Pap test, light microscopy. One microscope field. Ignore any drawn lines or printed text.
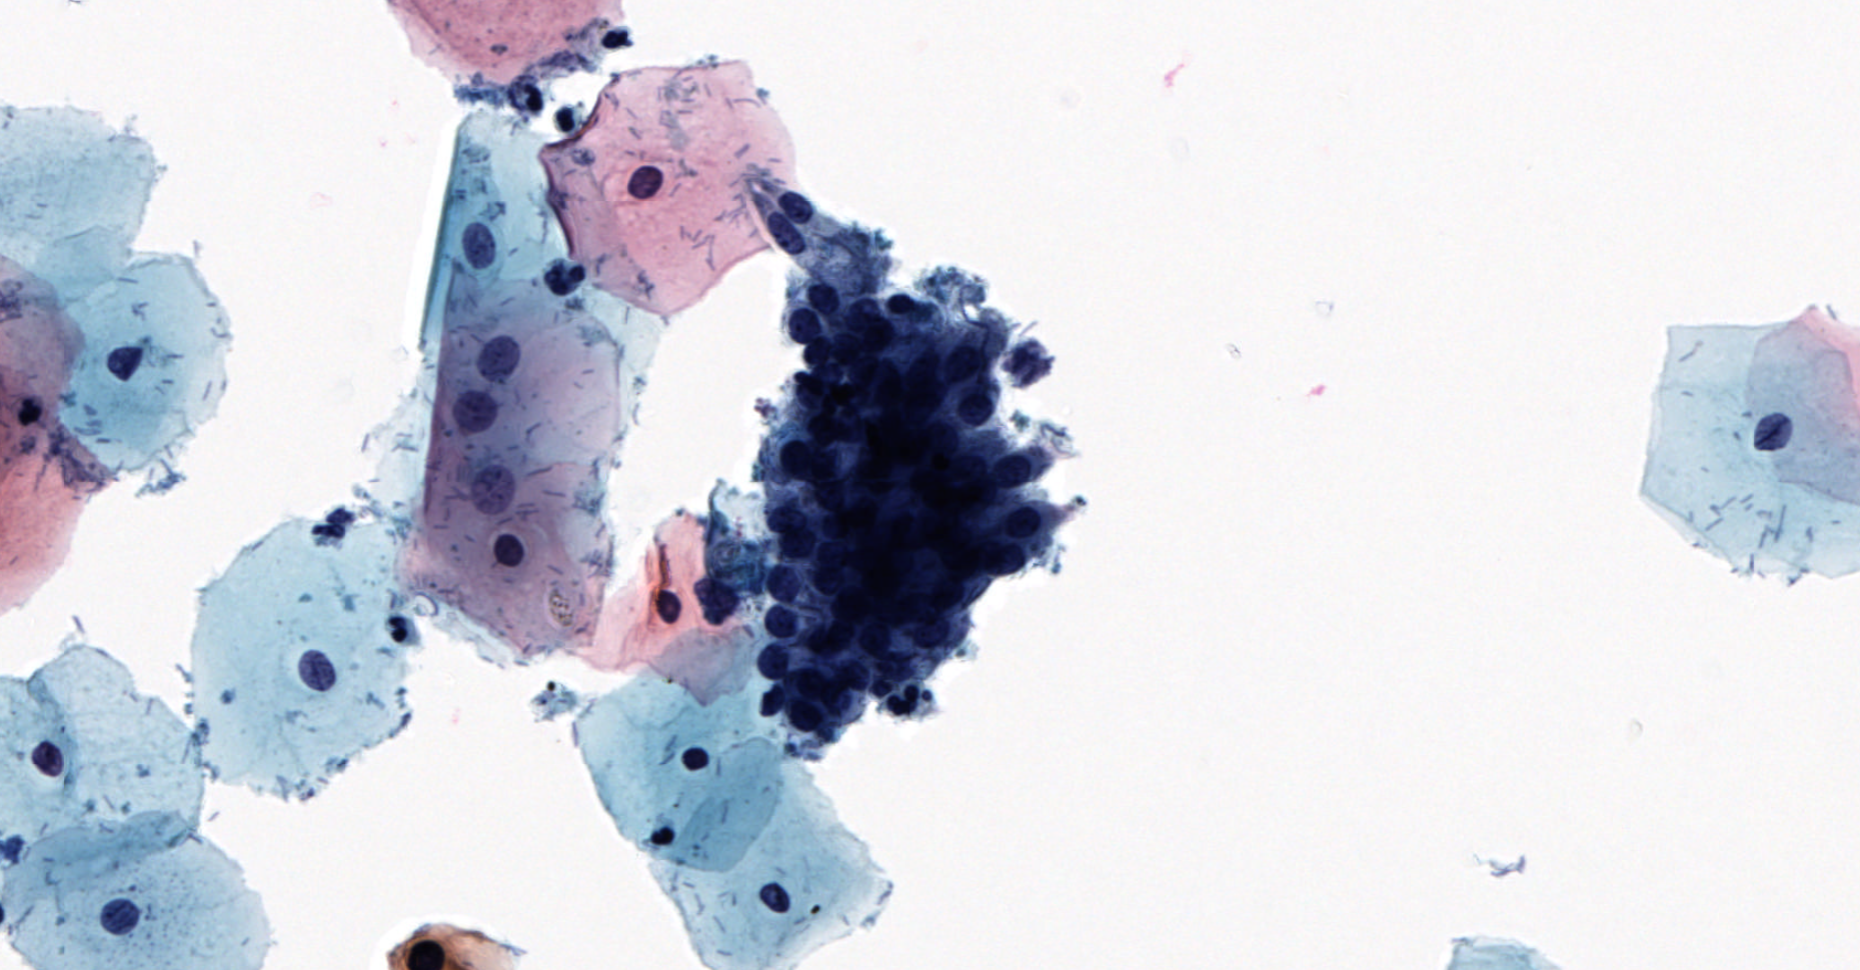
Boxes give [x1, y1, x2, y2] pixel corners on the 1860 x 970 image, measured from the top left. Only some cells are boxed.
Intermediate squamous cell(s) at [2, 641, 424, 967]
Intermediate squamous cell(s) at [9, 167, 247, 530]
Intermediate squamous cell(s) at [306, 7, 658, 624]
Endocervical glandular cell(s) at [664, 152, 1176, 783]
Intermediate squamous cell(s) at [1639, 274, 1860, 639]